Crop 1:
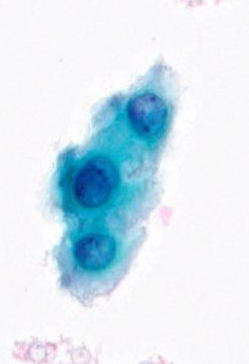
Pap test, light microscopy.
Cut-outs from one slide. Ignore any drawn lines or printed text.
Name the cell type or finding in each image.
Seen here: atypical squamous cells, cannot exclude HSIL (ASC-H) (category: epithelial cell abnormality, squamous).
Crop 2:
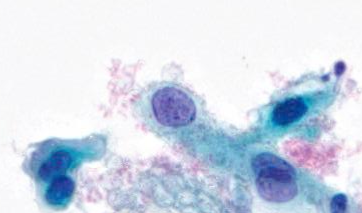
The finding here is HSIL.
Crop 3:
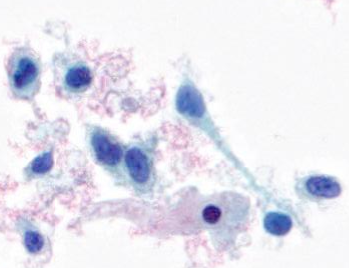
The finding here is HSIL.
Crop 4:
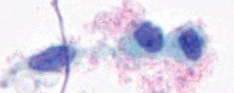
This shows HSIL.
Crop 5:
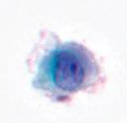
Read as HSIL.